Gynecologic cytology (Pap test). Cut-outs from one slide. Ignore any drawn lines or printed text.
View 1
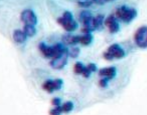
Finding: neutrophil(s)
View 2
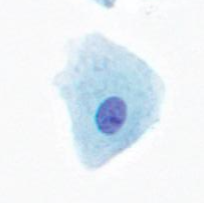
Finding: intermediate squamous cell(s)
Category: normal cellular component
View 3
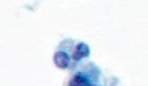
Finding: neutrophil(s)